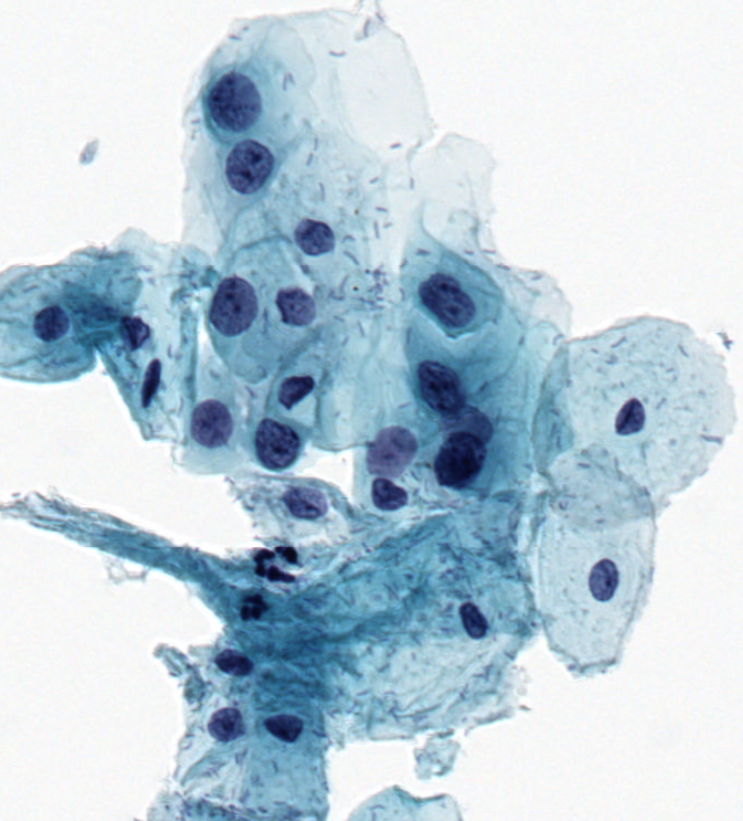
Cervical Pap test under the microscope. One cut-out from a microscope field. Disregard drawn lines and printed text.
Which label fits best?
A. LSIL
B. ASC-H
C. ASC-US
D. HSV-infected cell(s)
A. LSIL